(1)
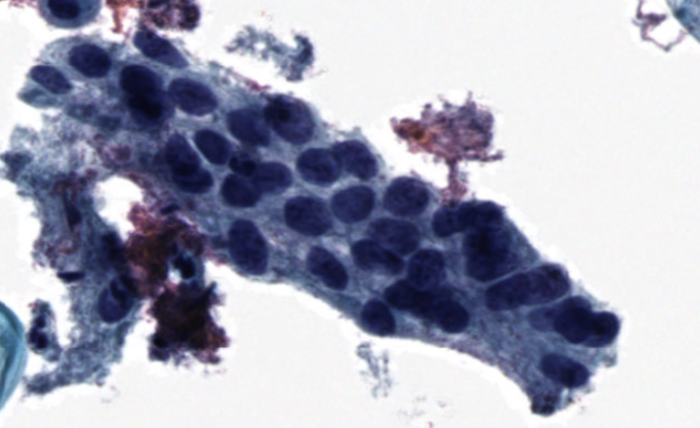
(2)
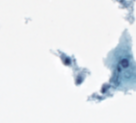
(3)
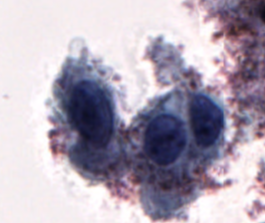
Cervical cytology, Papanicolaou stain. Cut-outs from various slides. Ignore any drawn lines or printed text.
Image 1: endocervical glandular cell(s)
Image 2: Trichomonas vaginalis
Image 3: squamous cell carcinoma (SCC)